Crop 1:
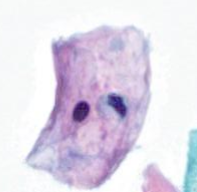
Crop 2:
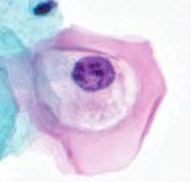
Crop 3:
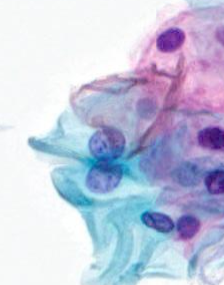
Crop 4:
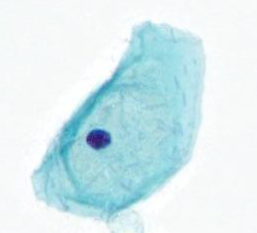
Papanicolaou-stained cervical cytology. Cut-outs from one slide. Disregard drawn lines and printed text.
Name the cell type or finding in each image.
Crop 1: superficial squamous cell(s)
Crop 2: low-grade squamous intraepithelial lesion (LSIL)
Crop 3: atypical squamous cells of undetermined significance (ASC-US)
Crop 4: superficial squamous cell(s)